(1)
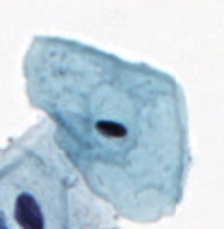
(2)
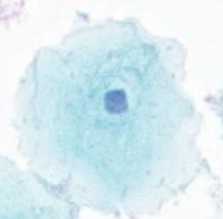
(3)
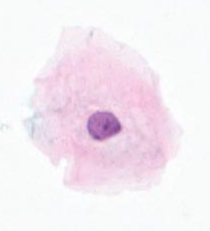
Cervical Pap test under the microscope.
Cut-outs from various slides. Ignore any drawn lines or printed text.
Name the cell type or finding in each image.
Image 1: superficial squamous cell(s)
Image 2: intermediate squamous cell(s)
Image 3: keratotic change